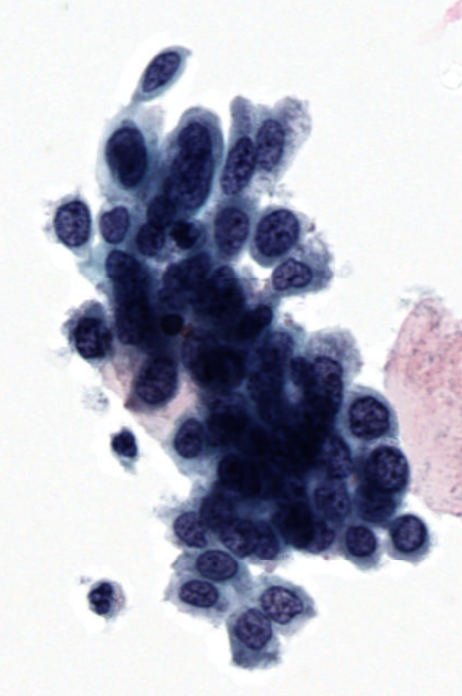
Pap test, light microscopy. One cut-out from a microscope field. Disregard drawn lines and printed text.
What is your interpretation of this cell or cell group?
Read as HSIL.